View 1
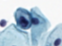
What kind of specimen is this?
Pap test, light microscopy.
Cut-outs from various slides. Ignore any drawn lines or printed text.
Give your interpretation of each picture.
Low-grade squamous intraepithelial lesion (LSIL).
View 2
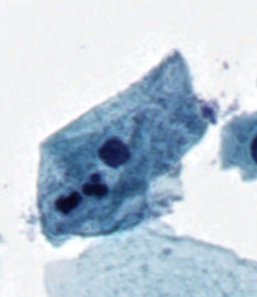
The finding here is intermediate squamous cell(s).
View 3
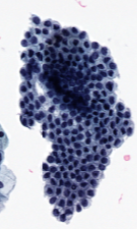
Endocervical glandular cell(s). Category: normal cellular component.
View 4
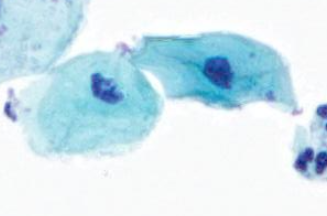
This shows low-grade squamous intraepithelial lesion (LSIL).